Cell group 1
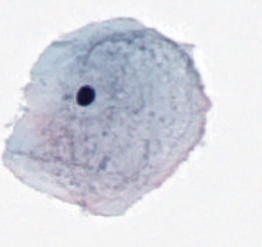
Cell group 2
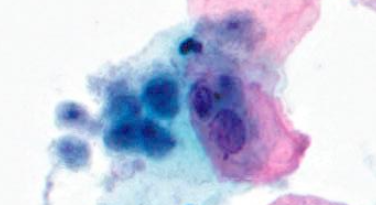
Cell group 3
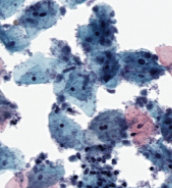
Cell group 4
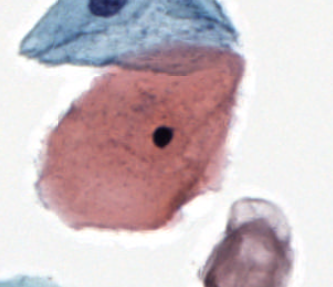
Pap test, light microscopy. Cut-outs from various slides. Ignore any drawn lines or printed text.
Cell group 1: superficial squamous cell(s)
Cell group 2: Trichomonas vaginalis
Cell group 3: shift in flora suggestive of bacterial vaginosis
Cell group 4: superficial squamous cell(s)